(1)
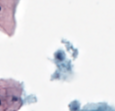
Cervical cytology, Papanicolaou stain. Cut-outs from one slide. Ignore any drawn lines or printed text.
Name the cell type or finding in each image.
Trichomonas vaginalis.
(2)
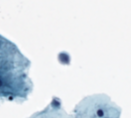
Trichomonas vaginalis.
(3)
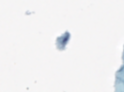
Seen here: Trichomonas vaginalis (category: organism).
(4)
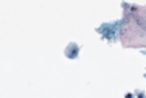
Read as Trichomonas vaginalis.
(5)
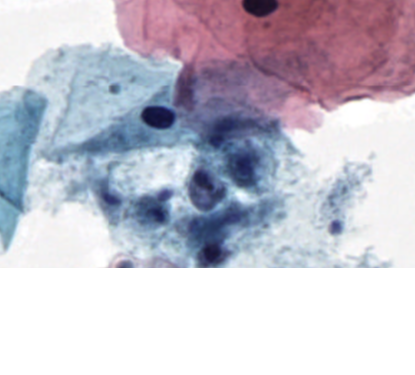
The finding here is Trichomonas vaginalis.
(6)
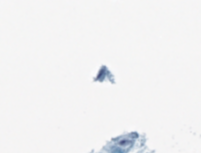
Read as Trichomonas vaginalis.